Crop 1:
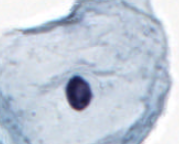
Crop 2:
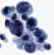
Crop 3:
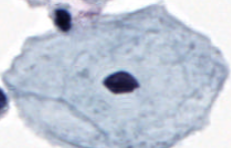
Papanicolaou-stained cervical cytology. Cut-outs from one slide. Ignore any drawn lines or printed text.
Crop 1: intermediate squamous cell(s)
Crop 2: atypical squamous cells, cannot exclude HSIL (ASC-H)
Crop 3: superficial squamous cell(s)